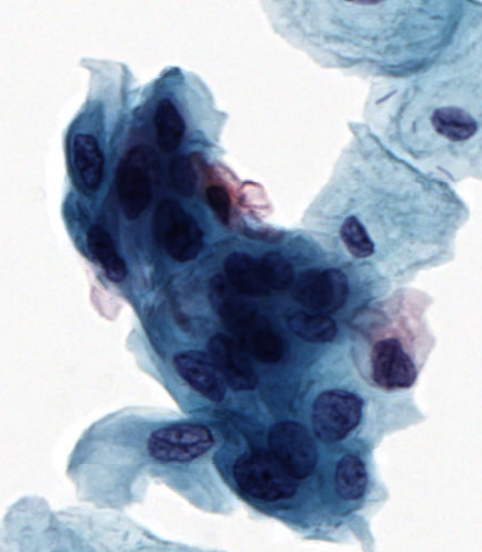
Cervical Pap test under the microscope.
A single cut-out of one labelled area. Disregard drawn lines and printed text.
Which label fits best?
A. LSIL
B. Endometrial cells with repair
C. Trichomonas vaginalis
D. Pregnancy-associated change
A. LSIL